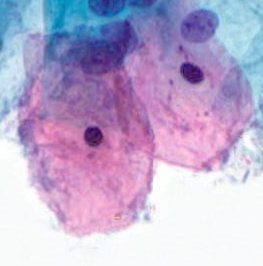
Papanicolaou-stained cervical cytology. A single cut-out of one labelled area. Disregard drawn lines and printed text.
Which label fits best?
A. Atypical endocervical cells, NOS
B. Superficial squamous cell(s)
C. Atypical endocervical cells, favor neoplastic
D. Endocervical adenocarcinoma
B. Superficial squamous cell(s)